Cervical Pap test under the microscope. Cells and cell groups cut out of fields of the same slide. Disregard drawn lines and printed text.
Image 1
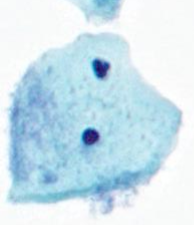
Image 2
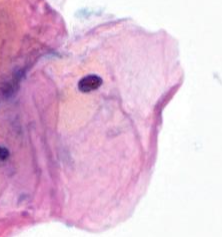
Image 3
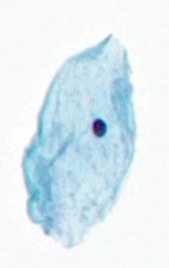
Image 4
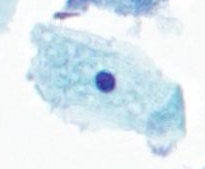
Image 1: intermediate squamous cell(s)
Image 2: superficial squamous cell(s)
Image 3: superficial squamous cell(s)
Image 4: intermediate squamous cell(s)